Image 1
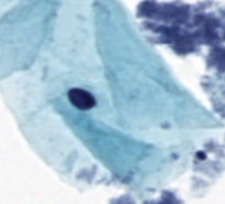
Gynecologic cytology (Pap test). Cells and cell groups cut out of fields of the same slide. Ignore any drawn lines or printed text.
Interpretation: superficial squamous cell(s).
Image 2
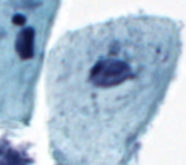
Intermediate squamous cell(s).
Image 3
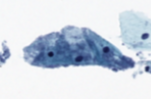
Interpretation: Gardnerella vaginalis (shift in flora suggestive of bacterial vaginosis).
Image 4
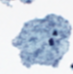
Seen here: Gardnerella vaginalis (shift in flora suggestive of bacterial vaginosis) (category: organism).
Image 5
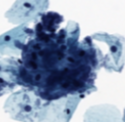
Interpretation: Gardnerella vaginalis (shift in flora suggestive of bacterial vaginosis).
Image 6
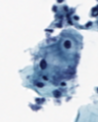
The finding here is Gardnerella vaginalis (shift in flora suggestive of bacterial vaginosis).
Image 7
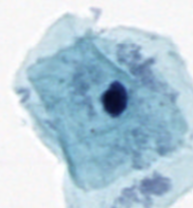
Seen here: superficial squamous cell(s) (category: normal cellular component).
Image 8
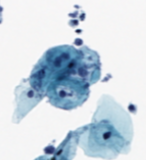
This shows Gardnerella vaginalis (shift in flora suggestive of bacterial vaginosis).